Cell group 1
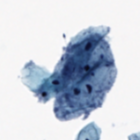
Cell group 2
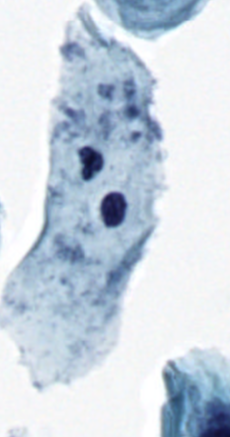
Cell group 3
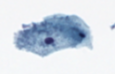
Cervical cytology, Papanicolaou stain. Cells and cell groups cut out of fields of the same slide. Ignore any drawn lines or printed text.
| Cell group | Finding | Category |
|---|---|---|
| 1 | Gardnerella vaginalis (shift in flora suggestive of bacterial vaginosis) | organism |
| 2 | Gardnerella vaginalis (shift in flora suggestive of bacterial vaginosis) | organism |
| 3 | Gardnerella vaginalis (shift in flora suggestive of bacterial vaginosis) | organism |